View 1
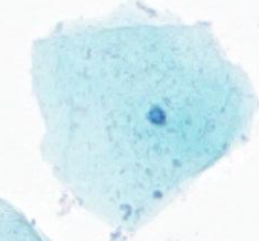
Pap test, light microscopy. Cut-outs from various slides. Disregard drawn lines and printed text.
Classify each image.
Interpretation: superficial squamous cell(s).
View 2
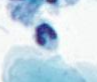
Neutrophil(s).
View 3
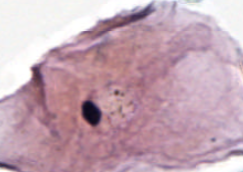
This shows superficial squamous cell(s).
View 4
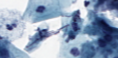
Interpretation: fungal organisms morphologically consistent with Candida spp.
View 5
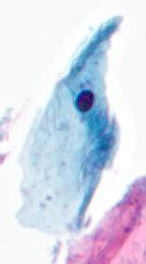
Seen here: superficial squamous cell(s) (category: normal cellular component).